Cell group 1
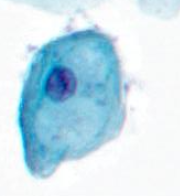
Gynecologic cytology (Pap test).
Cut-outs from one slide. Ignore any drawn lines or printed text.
Finding: squamous metaplasia
Category: non-neoplastic finding
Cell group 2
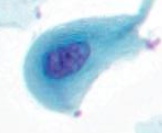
Finding: squamous metaplasia
Category: non-neoplastic finding
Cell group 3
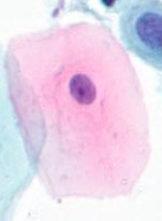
Finding: keratotic change
Category: non-neoplastic finding
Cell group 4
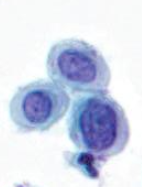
Finding: atypical squamous cells, cannot exclude HSIL (ASC-H)
Category: epithelial cell abnormality, squamous
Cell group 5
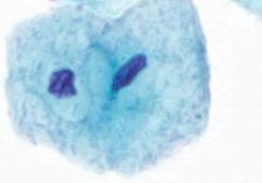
Finding: Gardnerella vaginalis
Category: organism